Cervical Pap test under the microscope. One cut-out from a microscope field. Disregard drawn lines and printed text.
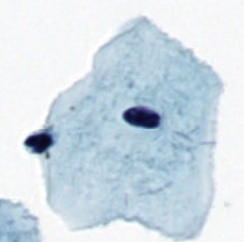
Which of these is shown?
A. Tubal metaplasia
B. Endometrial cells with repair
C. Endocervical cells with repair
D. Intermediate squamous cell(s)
D. Intermediate squamous cell(s)